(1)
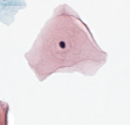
Gynecologic cytology (Pap test).
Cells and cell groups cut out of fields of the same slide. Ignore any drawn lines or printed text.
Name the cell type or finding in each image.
Superficial squamous cell(s). Category: normal cellular component.
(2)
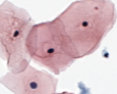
Interpretation: superficial squamous cell(s).